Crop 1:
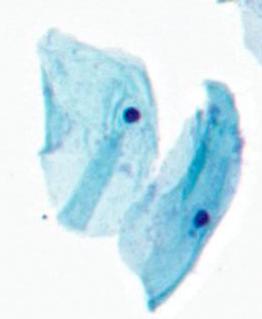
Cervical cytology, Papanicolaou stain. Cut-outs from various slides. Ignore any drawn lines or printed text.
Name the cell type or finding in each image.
The finding here is superficial squamous cell(s).
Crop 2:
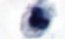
This shows polymorphonuclear neutrophil(s).
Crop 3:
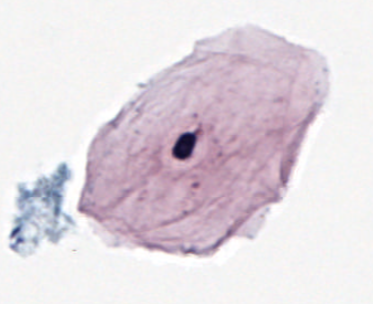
Interpretation: superficial squamous cell(s).
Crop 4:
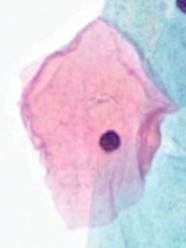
Seen here: superficial squamous cell(s) (category: normal cellular component).